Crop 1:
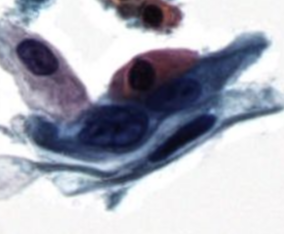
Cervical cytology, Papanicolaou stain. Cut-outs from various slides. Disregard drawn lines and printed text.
Finding: squamous cell carcinoma
Category: epithelial cell abnormality, squamous
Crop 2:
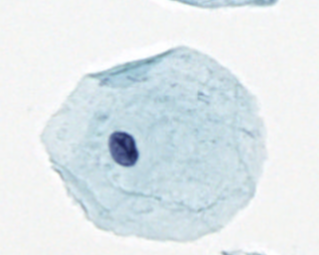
Finding: intermediate squamous cell(s)
Category: normal cellular component
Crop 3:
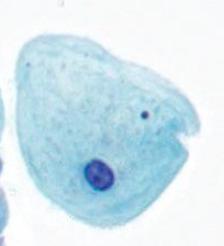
Finding: intermediate squamous cell(s)
Category: normal cellular component
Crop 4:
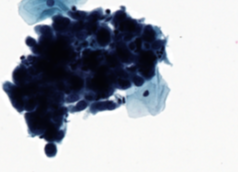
Finding: adenocarcinoma in situ (AIS)
Category: epithelial cell abnormality, glandular
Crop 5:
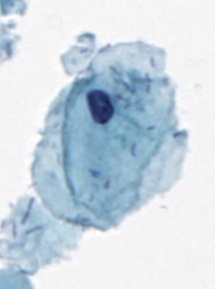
Finding: intermediate squamous cell(s)
Category: normal cellular component
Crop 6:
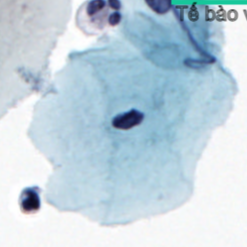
Finding: intermediate squamous cell(s)
Category: normal cellular component